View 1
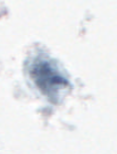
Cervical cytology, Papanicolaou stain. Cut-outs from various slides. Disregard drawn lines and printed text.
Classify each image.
Read as Trichomonas vaginalis.
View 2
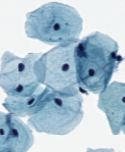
Seen here: intermediate squamous cell(s) (category: normal cellular component).
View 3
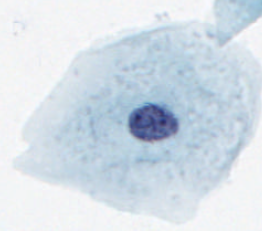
Intermediate squamous cell(s). Category: normal cellular component.
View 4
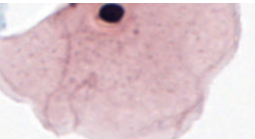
Superficial squamous cell(s). Category: normal cellular component.